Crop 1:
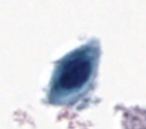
Cervical cytology, Papanicolaou stain.
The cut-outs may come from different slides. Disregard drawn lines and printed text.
Read as squamous metaplasia.
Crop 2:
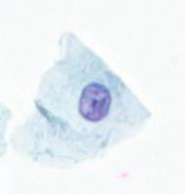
Interpretation: parabasal cell(s).